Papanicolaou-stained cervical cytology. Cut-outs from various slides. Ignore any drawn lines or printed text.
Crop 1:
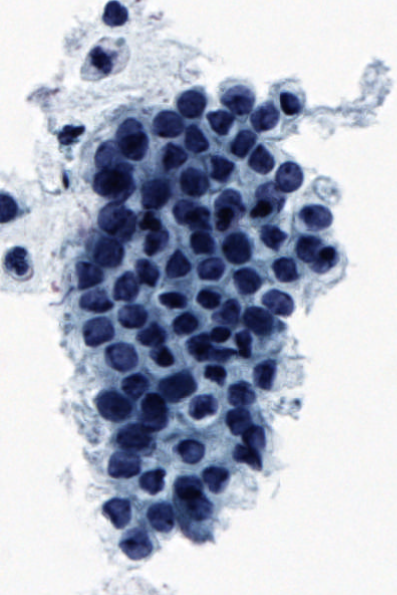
Interpretation: endocervical glandular cell(s).
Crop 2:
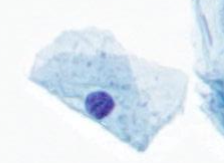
LSIL.
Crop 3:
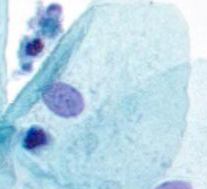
Intermediate squamous cell(s). Category: normal cellular component.